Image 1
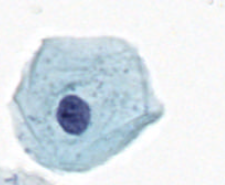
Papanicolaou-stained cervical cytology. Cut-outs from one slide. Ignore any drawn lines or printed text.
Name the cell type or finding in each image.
Intermediate squamous cell(s).
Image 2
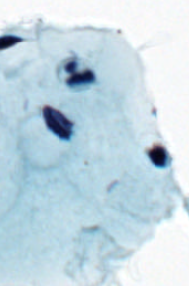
Superficial squamous cell(s).
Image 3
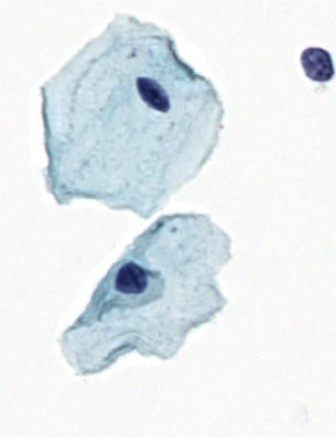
This shows intermediate squamous cell(s).
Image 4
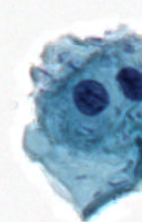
The finding here is intermediate squamous cell(s).
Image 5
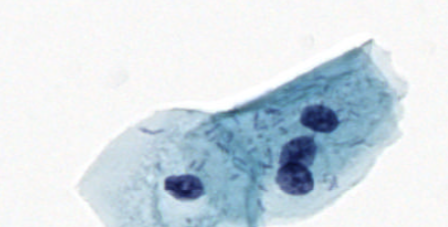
Read as ASC-US.